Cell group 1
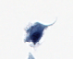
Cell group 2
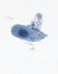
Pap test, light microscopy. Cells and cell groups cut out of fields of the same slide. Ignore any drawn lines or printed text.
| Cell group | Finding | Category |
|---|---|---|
| 1 | atypical squamous cells of undetermined significance (ASC-US) | epithelial cell abnormality, squamous |
| 2 | intermediate squamous cell(s) | normal cellular component |